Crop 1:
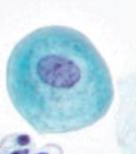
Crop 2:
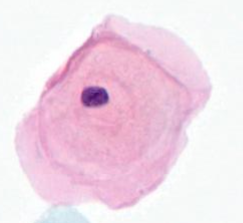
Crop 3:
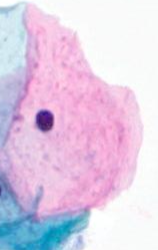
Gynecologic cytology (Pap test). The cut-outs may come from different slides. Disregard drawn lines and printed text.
Crop 1: squamous metaplasia
Crop 2: superficial squamous cell(s)
Crop 3: superficial squamous cell(s)